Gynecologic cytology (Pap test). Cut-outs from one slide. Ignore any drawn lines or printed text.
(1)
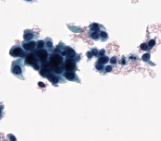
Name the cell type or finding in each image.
Squamous cell carcinoma. Category: epithelial cell abnormality, squamous.
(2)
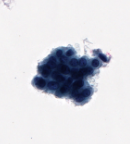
ASC-H. Category: epithelial cell abnormality, squamous.